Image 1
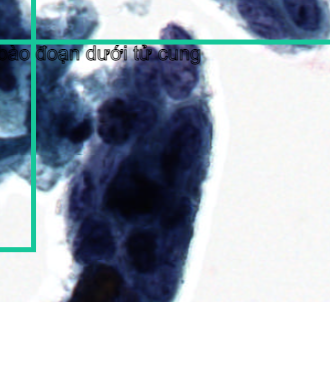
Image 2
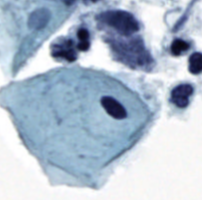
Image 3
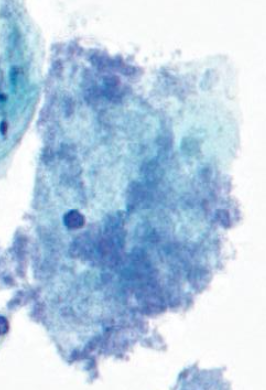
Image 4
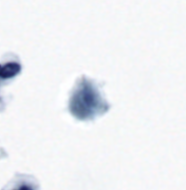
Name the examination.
Papanicolaou-stained cervical cytology.
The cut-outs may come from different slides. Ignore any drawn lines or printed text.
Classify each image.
Image 1: atypical endocervical cells, favor neoplastic
Image 2: intermediate squamous cell(s)
Image 3: Gardnerella vaginalis (shift in flora suggestive of bacterial vaginosis)
Image 4: Trichomonas vaginalis